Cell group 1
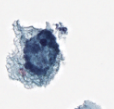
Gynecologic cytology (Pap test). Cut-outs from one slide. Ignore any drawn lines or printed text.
Shift in flora suggestive of bacterial vaginosis. Category: organism.
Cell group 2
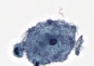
Interpretation: shift in flora suggestive of bacterial vaginosis.
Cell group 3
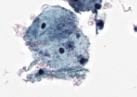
Read as shift in flora suggestive of bacterial vaginosis.
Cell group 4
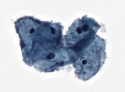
Shift in flora suggestive of bacterial vaginosis. Category: organism.
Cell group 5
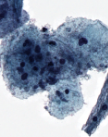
This shows shift in flora suggestive of bacterial vaginosis.